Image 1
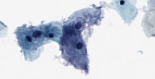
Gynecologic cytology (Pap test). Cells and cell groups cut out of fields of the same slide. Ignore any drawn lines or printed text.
Finding: Gardnerella vaginalis (shift in flora suggestive of bacterial vaginosis)
Category: organism
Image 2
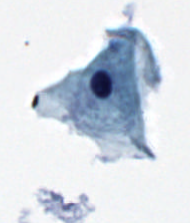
Finding: intermediate squamous cell(s)
Category: normal cellular component
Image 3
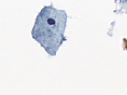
Finding: Gardnerella vaginalis (shift in flora suggestive of bacterial vaginosis)
Category: organism
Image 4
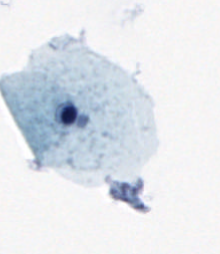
Finding: superficial squamous cell(s)
Category: normal cellular component
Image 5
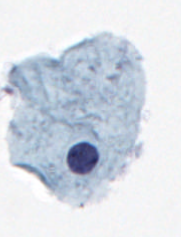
Finding: intermediate squamous cell(s)
Category: normal cellular component